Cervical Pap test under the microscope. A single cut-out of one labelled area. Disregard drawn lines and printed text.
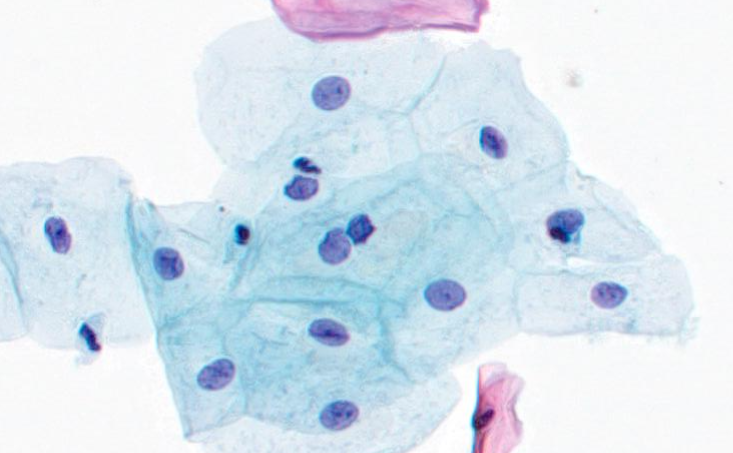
Interpretation: intermediate squamous cell(s).